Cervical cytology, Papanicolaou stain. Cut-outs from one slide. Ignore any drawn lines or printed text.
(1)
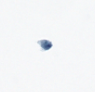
{"finding": "Trichomonas vaginalis", "category": "organism"}
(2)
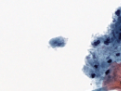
{"finding": "Trichomonas vaginalis", "category": "organism"}
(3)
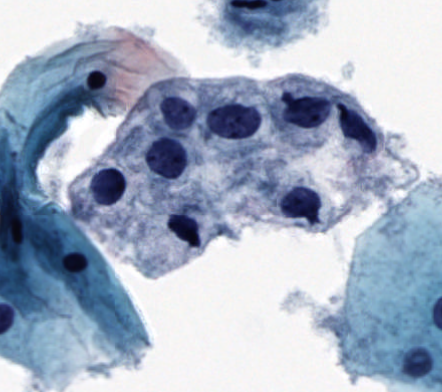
{"finding": "endocervical cell(s)", "category": "normal cellular component"}
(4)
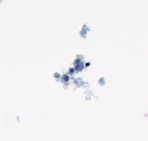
{"finding": "Trichomonas vaginalis", "category": "organism"}
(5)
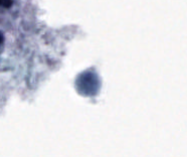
{"finding": "Trichomonas vaginalis", "category": "organism"}
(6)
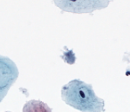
{"finding": "Trichomonas vaginalis", "category": "organism"}